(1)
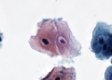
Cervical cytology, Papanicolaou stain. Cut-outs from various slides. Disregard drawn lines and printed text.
This shows squamous cell(s) with a perinuclear halo.
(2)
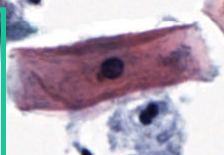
Superficial squamous cell(s).
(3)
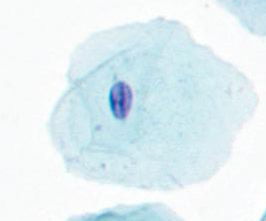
Intermediate squamous cell(s).
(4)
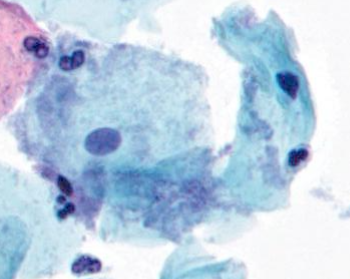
Seen here: shift in flora suggestive of bacterial vaginosis (category: organism).
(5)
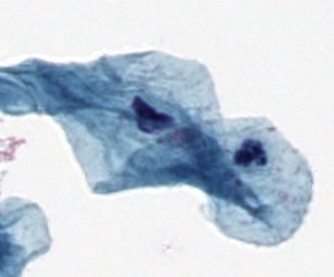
The finding here is intermediate squamous cell(s).